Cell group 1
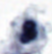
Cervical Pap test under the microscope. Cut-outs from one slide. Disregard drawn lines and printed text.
Read as neutrophil(s).
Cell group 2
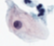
The finding here is superficial squamous cell(s).